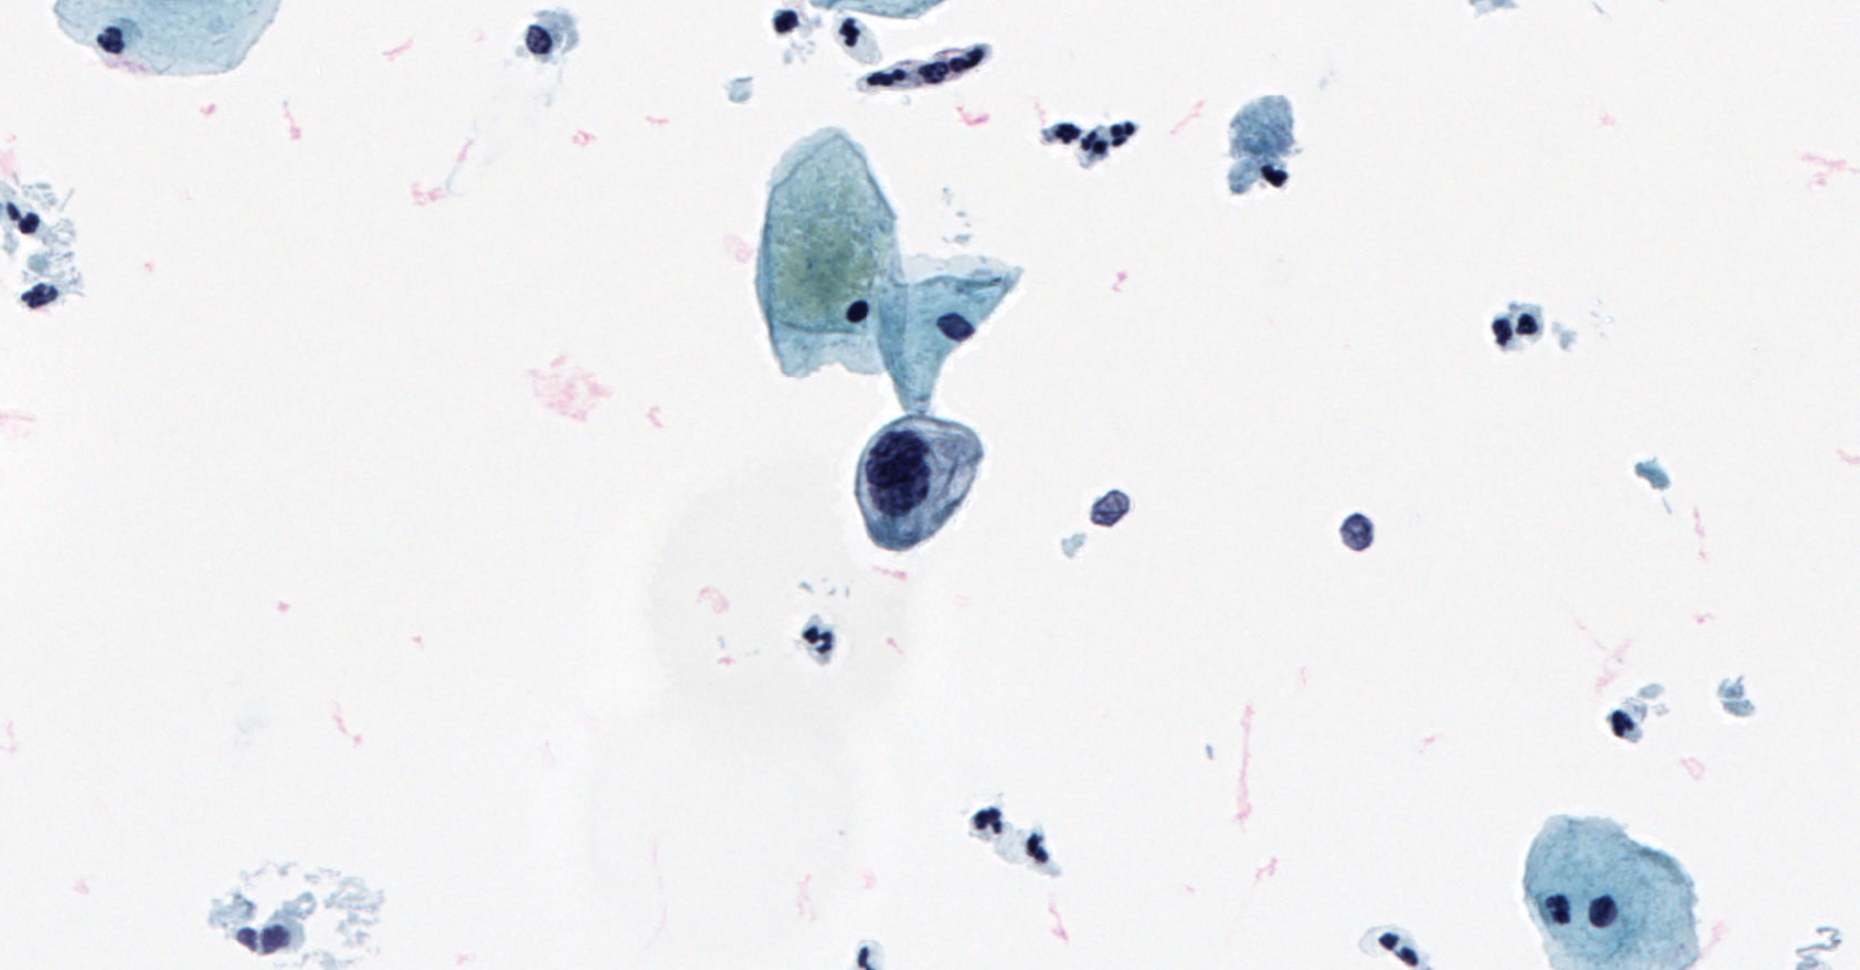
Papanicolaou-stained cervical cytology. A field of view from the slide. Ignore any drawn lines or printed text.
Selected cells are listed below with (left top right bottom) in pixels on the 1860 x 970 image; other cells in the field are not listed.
- (642 115 1034 370): pregnancy-associated change
- (778 383 1034 595): HSIL
- (1445 748 1764 970): intermediate squamous cell(s)